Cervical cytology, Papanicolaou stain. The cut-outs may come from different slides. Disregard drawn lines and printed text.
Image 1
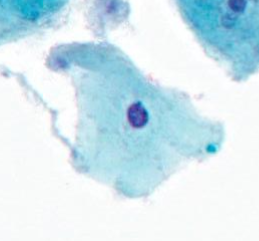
Finding: superficial squamous cell(s)
Category: normal cellular component
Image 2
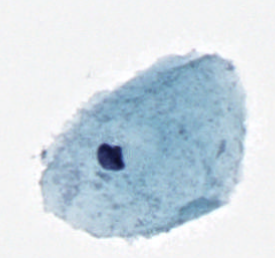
Finding: intermediate squamous cell(s)
Category: normal cellular component
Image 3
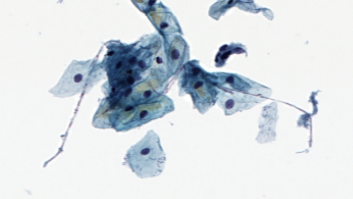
Finding: fungal organisms morphologically consistent with Candida spp.
Category: organism
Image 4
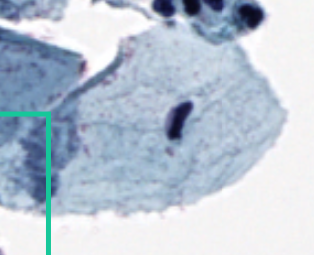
Finding: superficial squamous cell(s)
Category: normal cellular component
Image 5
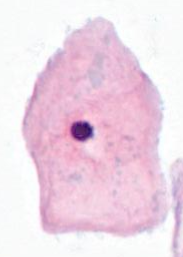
Finding: superficial squamous cell(s)
Category: normal cellular component
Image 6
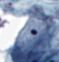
Finding: Gardnerella vaginalis
Category: organism
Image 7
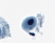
Finding: parabasal cell(s)
Category: normal cellular component
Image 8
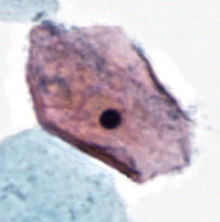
Finding: superficial squamous cell(s)
Category: normal cellular component